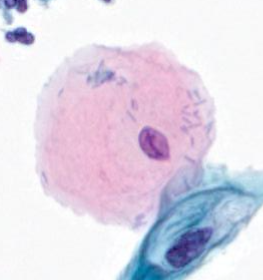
Gynecologic cytology (Pap test).
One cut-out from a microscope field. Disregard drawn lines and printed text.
{"finding": "LSIL", "category": "epithelial cell abnormality, squamous"}